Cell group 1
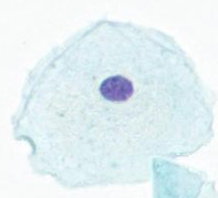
Pap test, light microscopy.
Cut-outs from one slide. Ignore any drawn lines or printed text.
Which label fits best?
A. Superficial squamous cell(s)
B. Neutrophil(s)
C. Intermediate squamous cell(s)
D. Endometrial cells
C. Intermediate squamous cell(s)
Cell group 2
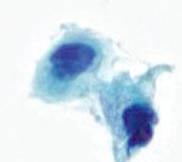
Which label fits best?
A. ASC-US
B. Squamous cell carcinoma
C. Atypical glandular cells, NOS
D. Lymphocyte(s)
C. Atypical glandular cells, NOS